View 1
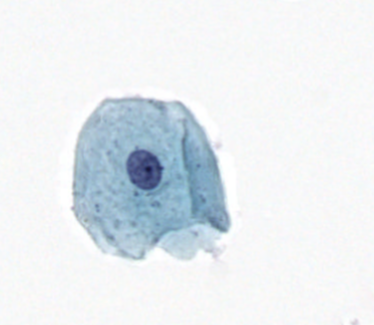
Cervical cytology, Papanicolaou stain.
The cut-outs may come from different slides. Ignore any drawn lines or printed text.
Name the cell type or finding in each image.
Intermediate squamous cell(s). Category: normal cellular component.
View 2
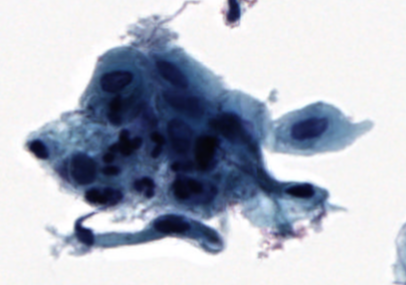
Squamous metaplasia. Category: non-neoplastic finding.